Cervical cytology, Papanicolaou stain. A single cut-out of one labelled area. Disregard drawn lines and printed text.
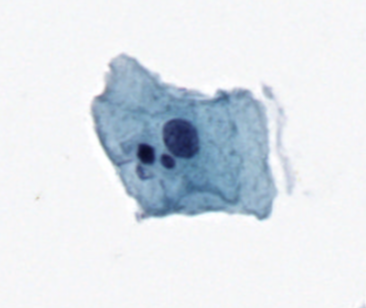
Read as intermediate squamous cell(s).